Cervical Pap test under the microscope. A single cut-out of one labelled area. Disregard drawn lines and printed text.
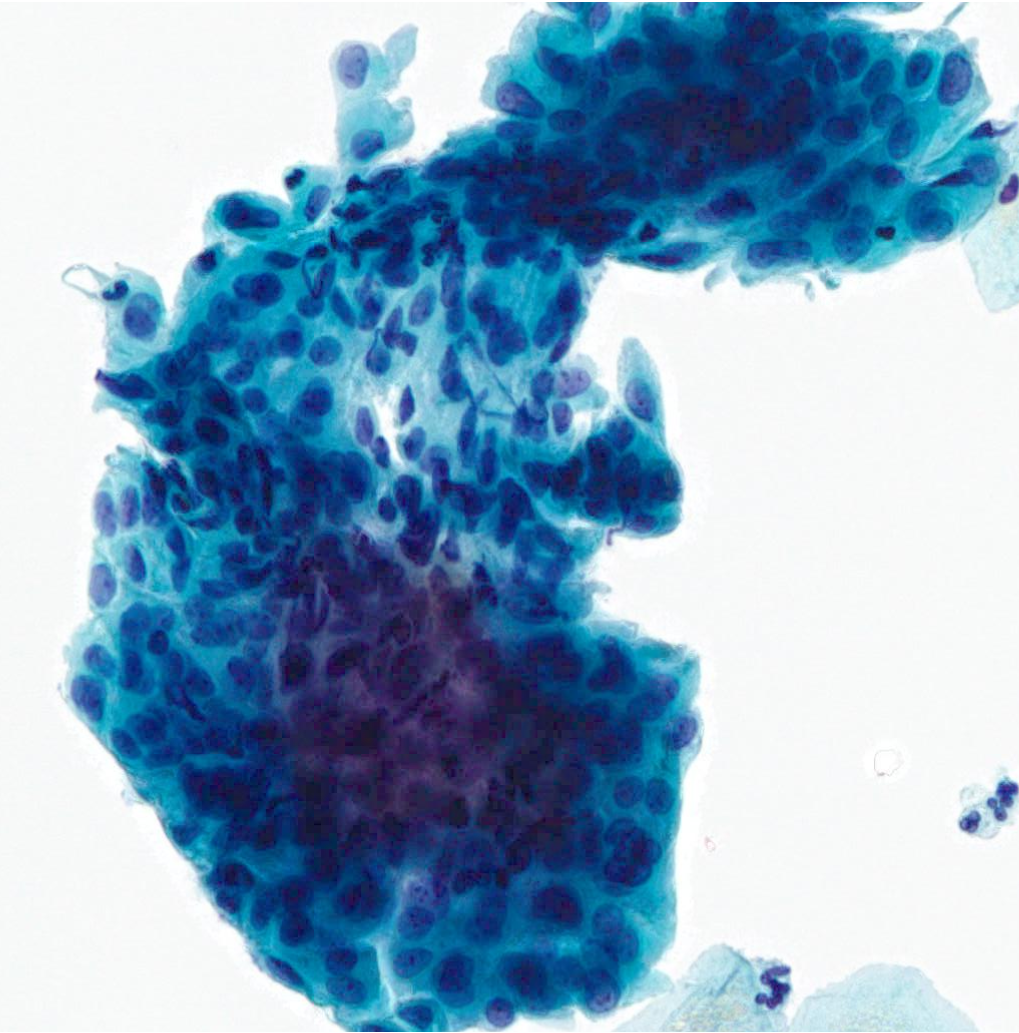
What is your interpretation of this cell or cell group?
The finding here is squamous metaplasia.